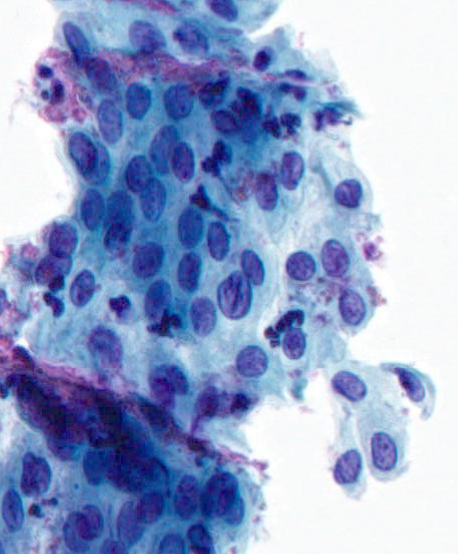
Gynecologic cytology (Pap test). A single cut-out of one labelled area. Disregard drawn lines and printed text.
Parabasal cell(s). Category: normal cellular component.